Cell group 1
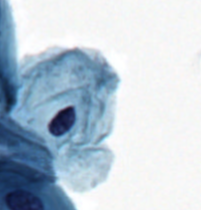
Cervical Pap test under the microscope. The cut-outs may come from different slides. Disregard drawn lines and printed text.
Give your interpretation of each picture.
Read as intermediate squamous cell(s).
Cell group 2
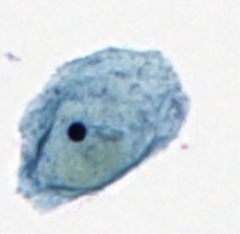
Seen here: superficial squamous cell(s) (category: normal cellular component).
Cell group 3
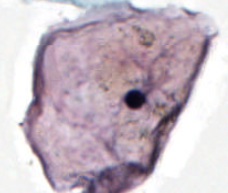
Read as superficial squamous cell(s).
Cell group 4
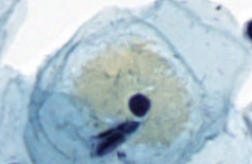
Superficial squamous cell(s).
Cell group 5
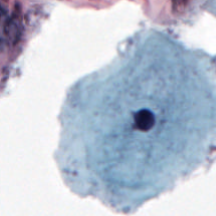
Seen here: intermediate squamous cell(s) (category: normal cellular component).
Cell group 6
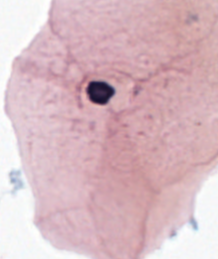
The finding here is superficial squamous cell(s).